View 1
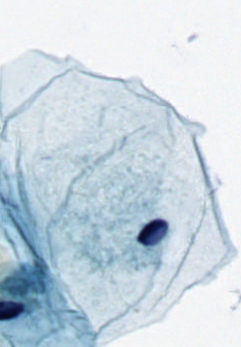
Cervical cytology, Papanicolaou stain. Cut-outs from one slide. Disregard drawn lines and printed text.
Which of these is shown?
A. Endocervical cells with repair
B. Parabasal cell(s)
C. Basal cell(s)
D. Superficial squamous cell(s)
D. Superficial squamous cell(s)
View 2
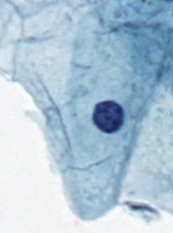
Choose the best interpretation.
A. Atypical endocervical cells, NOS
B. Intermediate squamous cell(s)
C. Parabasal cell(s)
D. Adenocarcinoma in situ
B. Intermediate squamous cell(s)
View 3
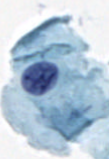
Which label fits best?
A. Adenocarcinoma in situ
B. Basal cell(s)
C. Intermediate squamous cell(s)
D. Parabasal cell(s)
C. Intermediate squamous cell(s)